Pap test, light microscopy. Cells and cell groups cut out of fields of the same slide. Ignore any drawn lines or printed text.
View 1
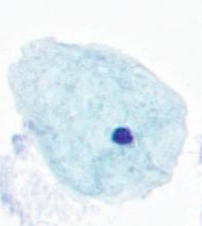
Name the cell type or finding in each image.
Intermediate squamous cell(s). Category: normal cellular component.
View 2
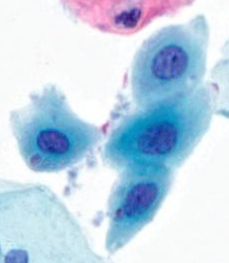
Squamous metaplasia. Category: non-neoplastic finding.
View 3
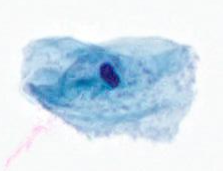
Seen here: Gardnerella vaginalis (shift in flora suggestive of bacterial vaginosis) (category: organism).
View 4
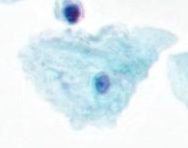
Intermediate squamous cell(s). Category: normal cellular component.
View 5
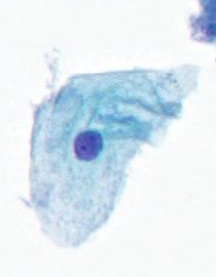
Read as intermediate squamous cell(s).
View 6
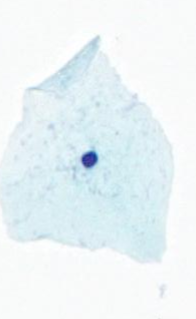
Interpretation: superficial squamous cell(s).